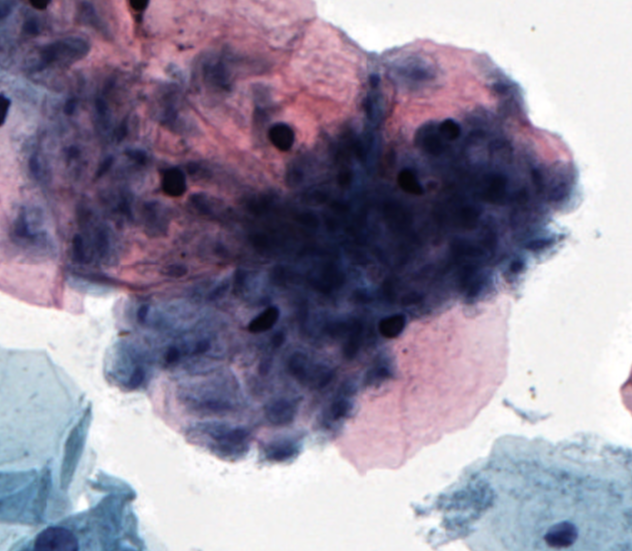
Gynecologic cytology (Pap test).
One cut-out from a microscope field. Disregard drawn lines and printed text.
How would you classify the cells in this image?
Trichomonas vaginalis. Category: organism.